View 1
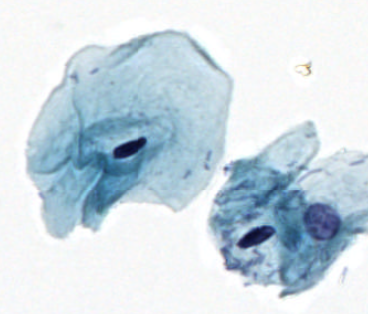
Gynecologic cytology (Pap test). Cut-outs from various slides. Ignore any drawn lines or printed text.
Seen here: superficial squamous cell(s) (category: normal cellular component).
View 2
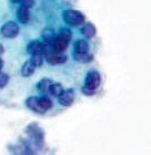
This shows polymorphonuclear neutrophil(s).
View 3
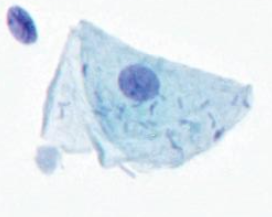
Intermediate squamous cell(s).